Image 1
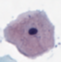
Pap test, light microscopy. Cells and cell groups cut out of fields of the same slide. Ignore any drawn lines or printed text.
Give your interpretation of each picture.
Seen here: superficial squamous cell(s) (category: normal cellular component).
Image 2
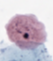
The finding here is superficial squamous cell(s).
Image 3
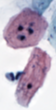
Superficial squamous cell(s).